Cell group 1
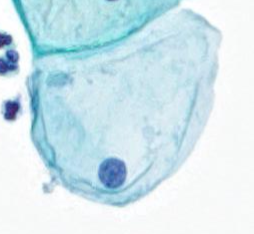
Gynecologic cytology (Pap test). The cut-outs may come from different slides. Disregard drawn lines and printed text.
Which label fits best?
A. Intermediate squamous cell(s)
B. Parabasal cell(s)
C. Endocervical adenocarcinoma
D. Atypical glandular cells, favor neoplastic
A. Intermediate squamous cell(s)
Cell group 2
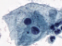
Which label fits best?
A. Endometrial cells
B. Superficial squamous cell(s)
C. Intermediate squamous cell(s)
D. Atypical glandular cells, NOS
C. Intermediate squamous cell(s)